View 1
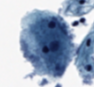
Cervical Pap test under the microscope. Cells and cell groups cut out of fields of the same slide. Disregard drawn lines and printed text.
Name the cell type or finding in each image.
Shift in flora suggestive of bacterial vaginosis. Category: organism.
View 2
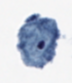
This shows shift in flora suggestive of bacterial vaginosis.
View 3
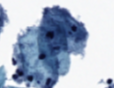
Seen here: shift in flora suggestive of bacterial vaginosis (category: organism).
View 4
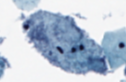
Shift in flora suggestive of bacterial vaginosis.
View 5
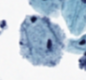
Shift in flora suggestive of bacterial vaginosis. Category: organism.
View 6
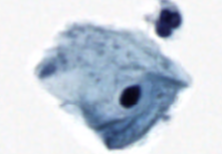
Read as superficial squamous cell(s).
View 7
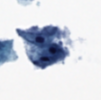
Interpretation: shift in flora suggestive of bacterial vaginosis.
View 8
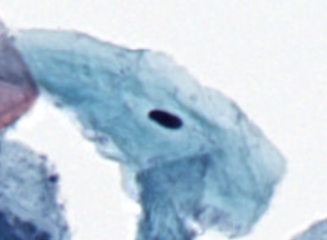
Seen here: superficial squamous cell(s) (category: normal cellular component).